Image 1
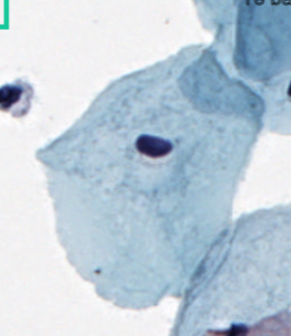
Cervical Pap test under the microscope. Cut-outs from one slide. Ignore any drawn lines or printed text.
{"finding": "superficial squamous cell(s)", "category": "normal cellular component"}
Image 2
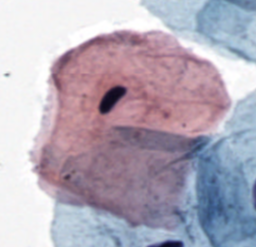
{"finding": "superficial squamous cell(s)", "category": "normal cellular component"}
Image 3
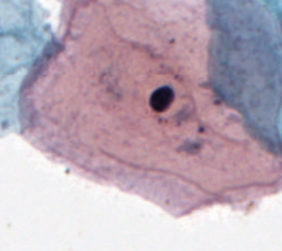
{"finding": "superficial squamous cell(s)", "category": "normal cellular component"}